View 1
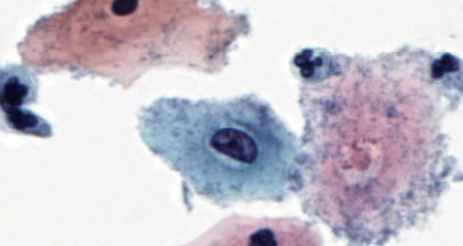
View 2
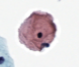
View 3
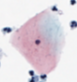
Cervical Pap test under the microscope.
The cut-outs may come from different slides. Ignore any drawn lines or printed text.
{"view_1": "Gardnerella vaginalis", "view_2": "superficial squamous cell(s)", "view_3": "superficial squamous cell(s)"}